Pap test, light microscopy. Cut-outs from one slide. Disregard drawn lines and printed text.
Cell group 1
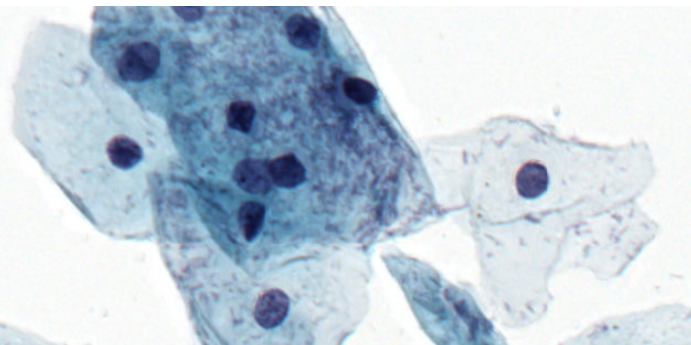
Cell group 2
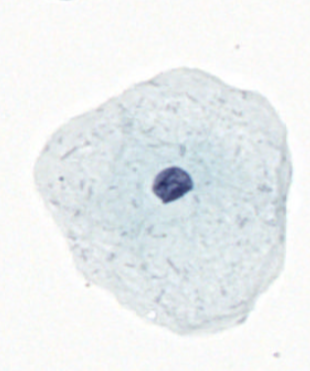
{"cell_group_1": "intermediate squamous cell(s)", "cell_group_2": "intermediate squamous cell(s)"}